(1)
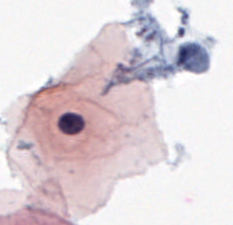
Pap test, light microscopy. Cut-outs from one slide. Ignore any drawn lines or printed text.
Superficial squamous cell(s).
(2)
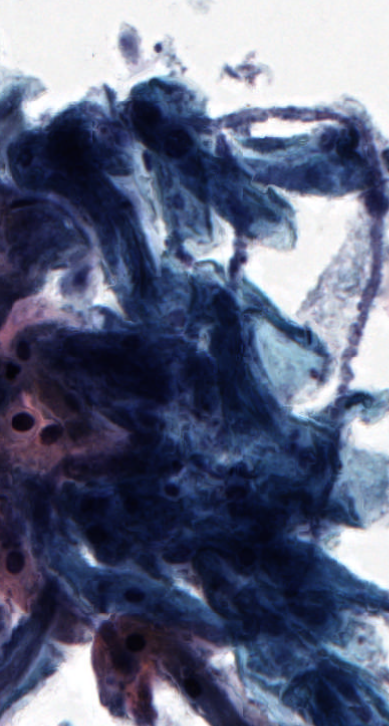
Read as fungal organisms morphologically consistent with Candida spp.
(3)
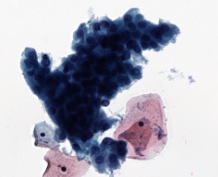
Interpretation: endocervical cell(s).
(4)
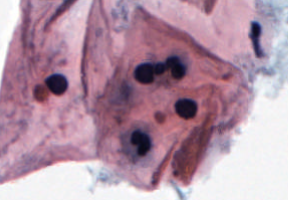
Read as superficial squamous cell(s).
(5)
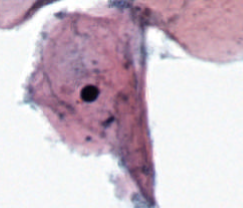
Interpretation: superficial squamous cell(s).